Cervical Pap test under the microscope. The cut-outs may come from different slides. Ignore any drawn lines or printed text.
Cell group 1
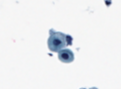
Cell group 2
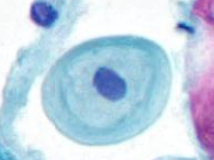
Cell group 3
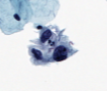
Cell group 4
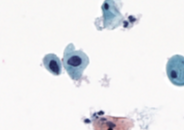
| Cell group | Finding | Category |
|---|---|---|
| 1 | squamous metaplasia | non-neoplastic finding |
| 2 | intermediate squamous cell(s) | normal cellular component |
| 3 | high-grade squamous intraepithelial lesion (HSIL) | epithelial cell abnormality, squamous |
| 4 | high-grade squamous intraepithelial lesion (HSIL) | epithelial cell abnormality, squamous |